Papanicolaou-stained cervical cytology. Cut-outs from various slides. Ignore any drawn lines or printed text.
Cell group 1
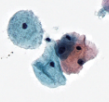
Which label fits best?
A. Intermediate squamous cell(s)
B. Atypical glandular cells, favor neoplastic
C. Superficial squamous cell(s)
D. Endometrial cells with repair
C. Superficial squamous cell(s)
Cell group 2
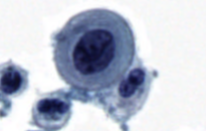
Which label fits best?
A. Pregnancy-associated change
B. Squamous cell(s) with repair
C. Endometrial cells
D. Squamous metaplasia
D. Squamous metaplasia